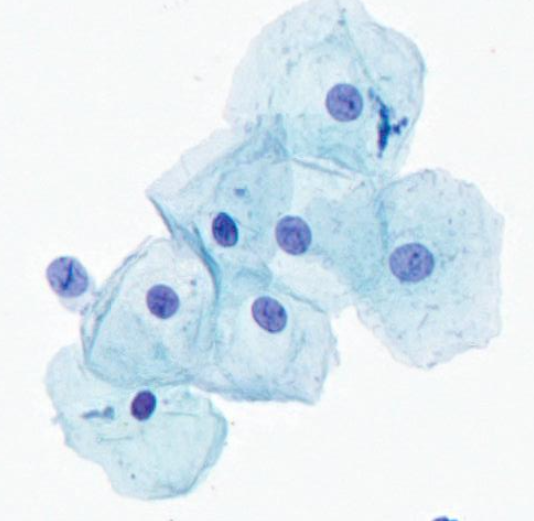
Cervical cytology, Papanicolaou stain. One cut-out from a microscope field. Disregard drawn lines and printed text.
{"finding": "intermediate squamous cell(s)", "category": "normal cellular component"}